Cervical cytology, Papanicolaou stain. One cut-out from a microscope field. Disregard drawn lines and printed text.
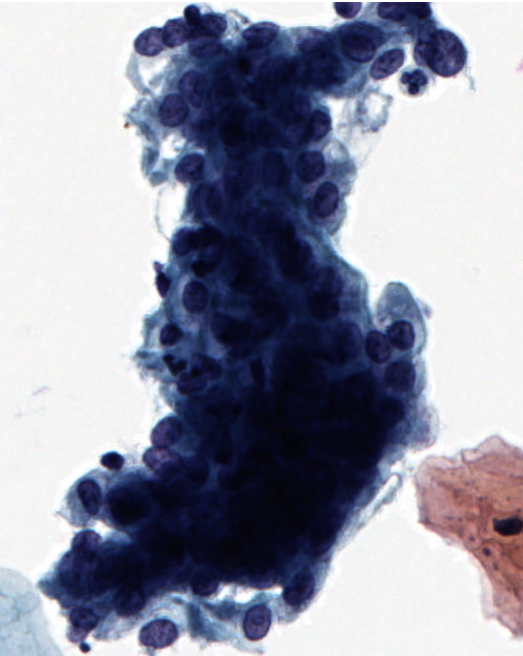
This shows HSIL.